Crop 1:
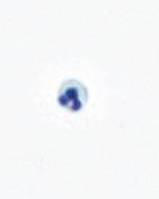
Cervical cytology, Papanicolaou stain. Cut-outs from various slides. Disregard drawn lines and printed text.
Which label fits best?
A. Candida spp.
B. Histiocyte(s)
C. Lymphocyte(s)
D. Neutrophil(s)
D. Neutrophil(s)
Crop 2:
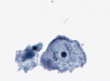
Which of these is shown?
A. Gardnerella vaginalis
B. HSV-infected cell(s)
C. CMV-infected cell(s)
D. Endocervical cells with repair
A. Gardnerella vaginalis